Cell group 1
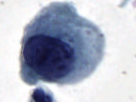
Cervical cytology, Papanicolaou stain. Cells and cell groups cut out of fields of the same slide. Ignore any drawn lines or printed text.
Finding: ASC-H
Category: epithelial cell abnormality, squamous
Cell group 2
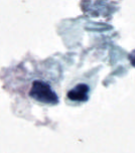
Finding: polymorphonuclear neutrophil(s)
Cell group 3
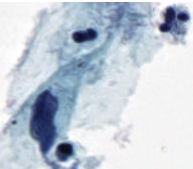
Finding: intermediate squamous cell(s)
Category: normal cellular component
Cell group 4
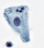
Finding: shift in flora suggestive of bacterial vaginosis
Category: organism